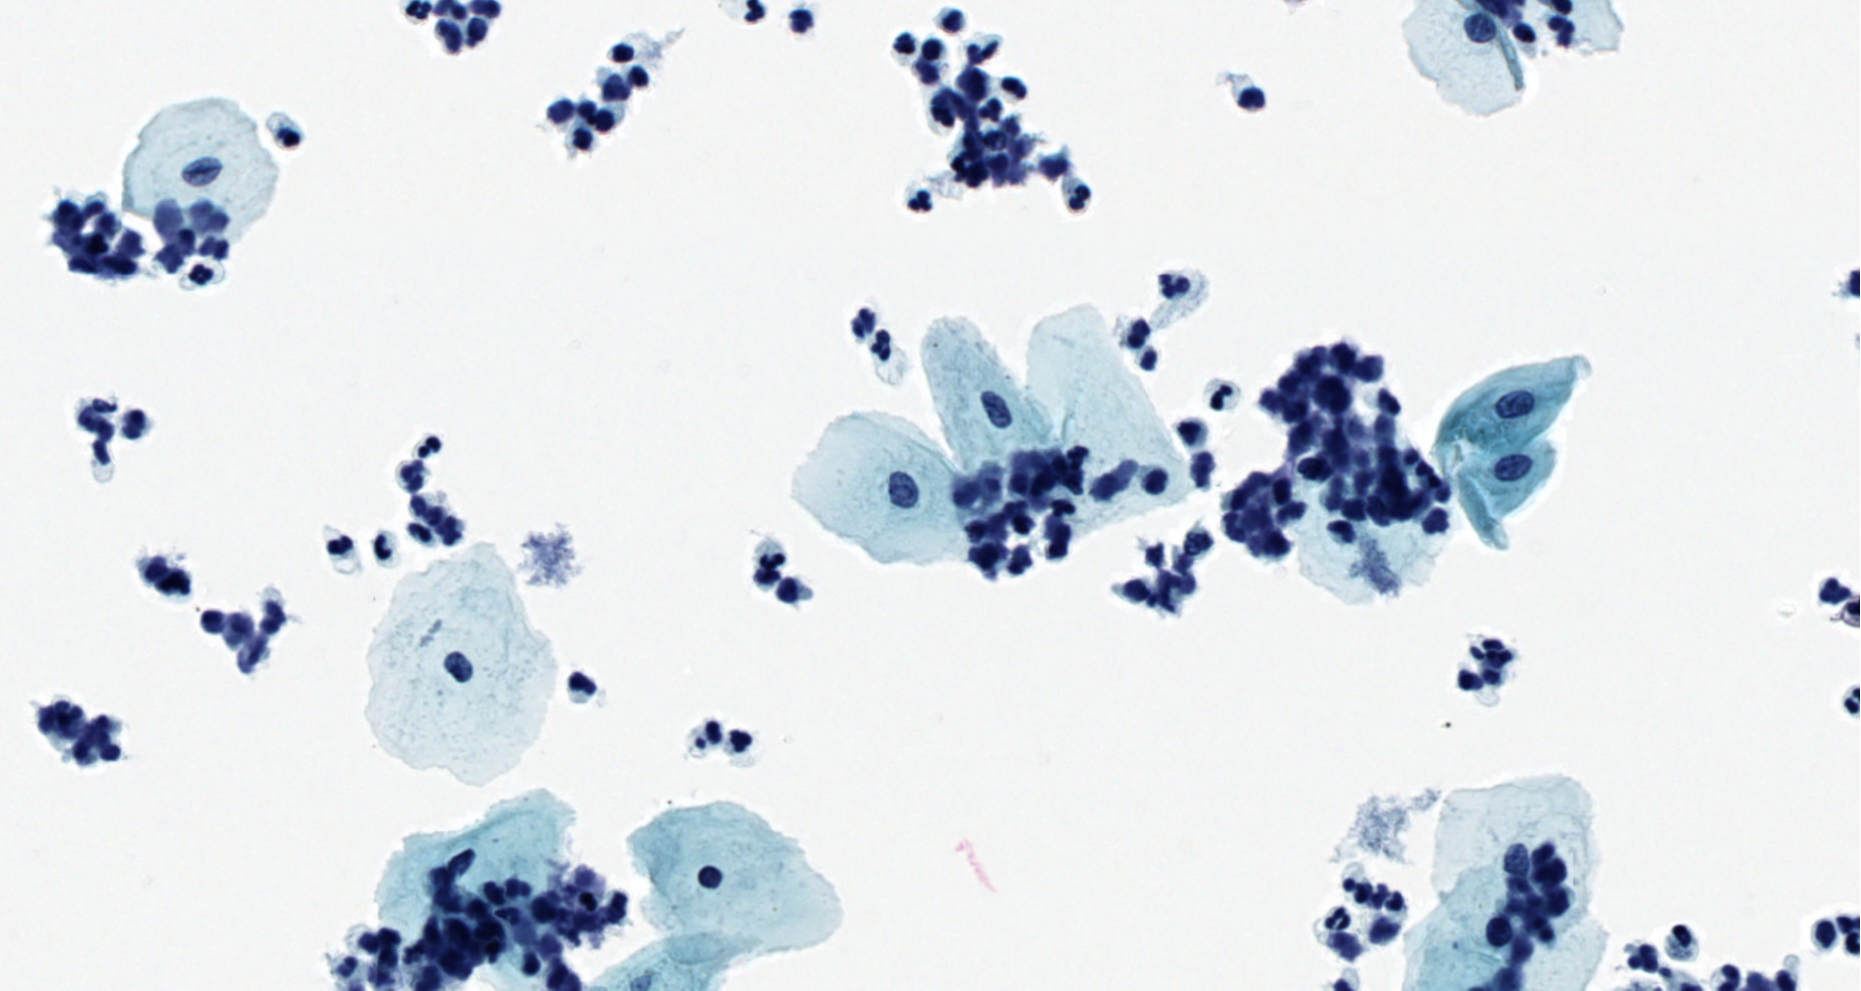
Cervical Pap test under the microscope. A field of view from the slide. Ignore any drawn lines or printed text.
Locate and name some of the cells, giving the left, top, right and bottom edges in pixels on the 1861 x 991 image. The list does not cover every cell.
1. Polymorphonuclear neutrophil(s): left=48, top=383, right=192, bottom=492
2. Intermediate squamous cell(s): left=122, top=92, right=293, bottom=254
3. Polymorphonuclear neutrophil(s): left=293, top=418, right=498, bottom=564
4. Polymorphonuclear neutrophil(s): left=824, top=284, right=936, bottom=424
5. Polymorphonuclear neutrophil(s): left=907, top=15, right=1111, bottom=210
6. Polymorphonuclear neutrophil(s): left=1122, top=236, right=1227, bottom=374
7. Polymorphonuclear neutrophil(s): left=1294, top=840, right=1404, bottom=938
8. Intermediate squamous cell(s): left=1430, top=333, right=1603, bottom=586